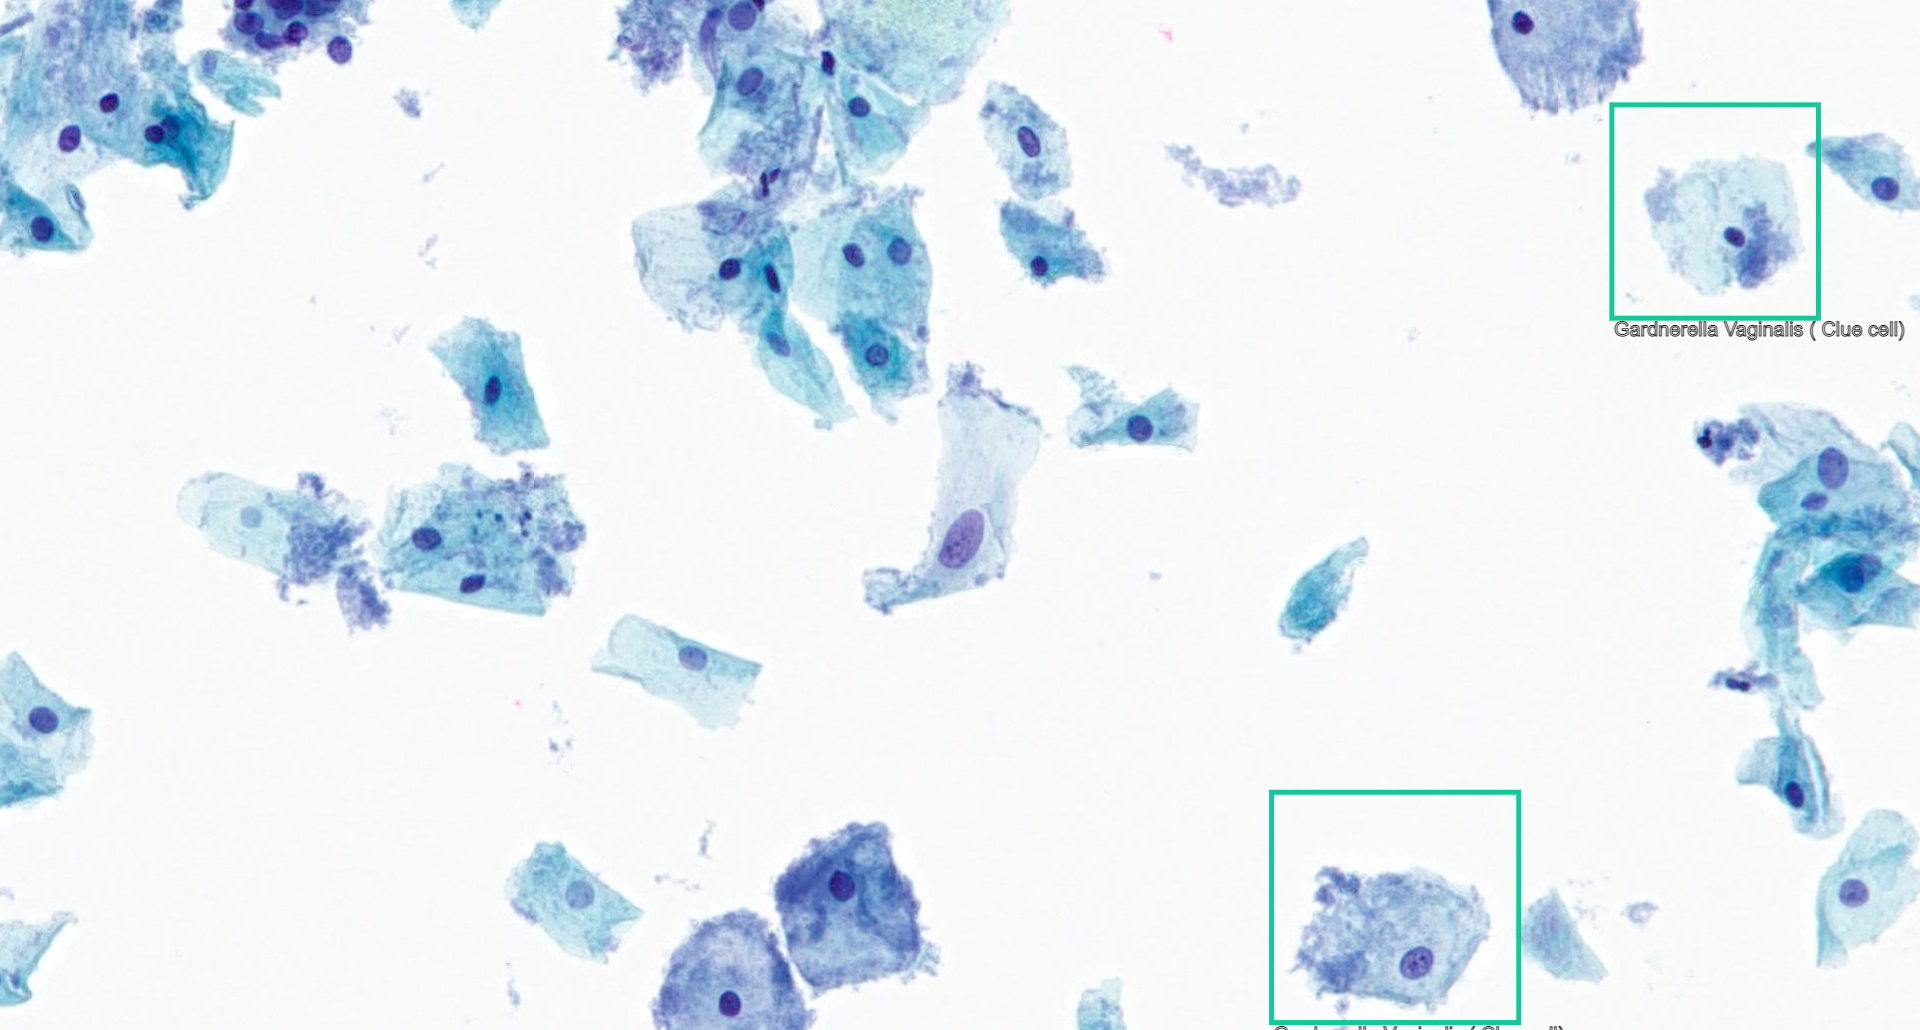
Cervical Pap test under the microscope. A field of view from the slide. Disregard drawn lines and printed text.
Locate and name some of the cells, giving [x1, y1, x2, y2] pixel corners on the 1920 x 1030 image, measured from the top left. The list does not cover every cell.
Superficial squamous cell(s) at [420, 310, 586, 472]
Gardnerella vaginalis at [748, 813, 967, 1016]
Gardnerella vaginalis at [950, 56, 1123, 306]
Gardnerella vaginalis at [1272, 792, 1519, 1023]
Gardnerella vaginalis at [1612, 105, 1818, 318]